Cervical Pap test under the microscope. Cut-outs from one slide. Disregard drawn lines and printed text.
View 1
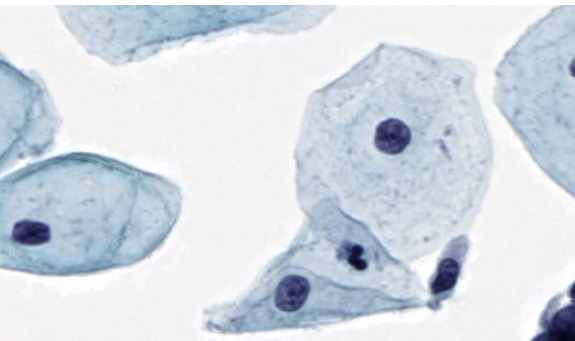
Interpretation: intermediate squamous cell(s).
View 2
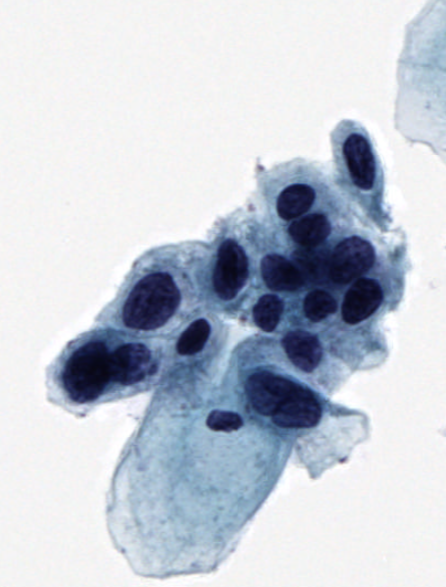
Read as high-grade squamous intraepithelial lesion (HSIL).
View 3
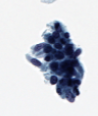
Endocervical glandular cell(s).